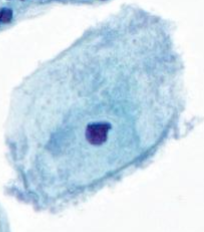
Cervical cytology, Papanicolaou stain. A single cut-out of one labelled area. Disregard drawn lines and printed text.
The finding here is Gardnerella vaginalis (shift in flora suggestive of bacterial vaginosis).